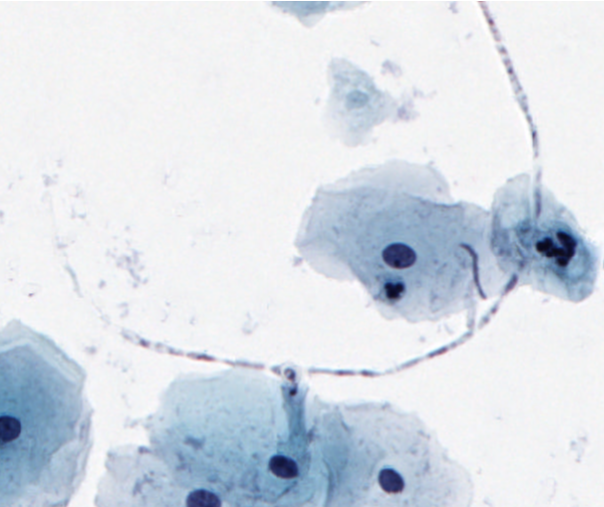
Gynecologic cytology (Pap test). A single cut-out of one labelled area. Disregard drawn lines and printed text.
Read as Candida spp.